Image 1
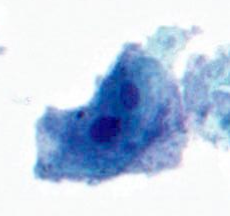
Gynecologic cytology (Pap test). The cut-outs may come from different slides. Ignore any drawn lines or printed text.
Interpretation: shift in flora suggestive of bacterial vaginosis.
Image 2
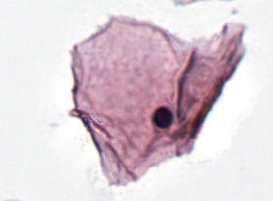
The finding here is superficial squamous cell(s).
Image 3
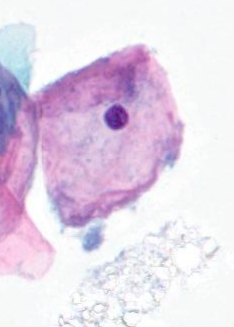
Intermediate squamous cell(s). Category: normal cellular component.
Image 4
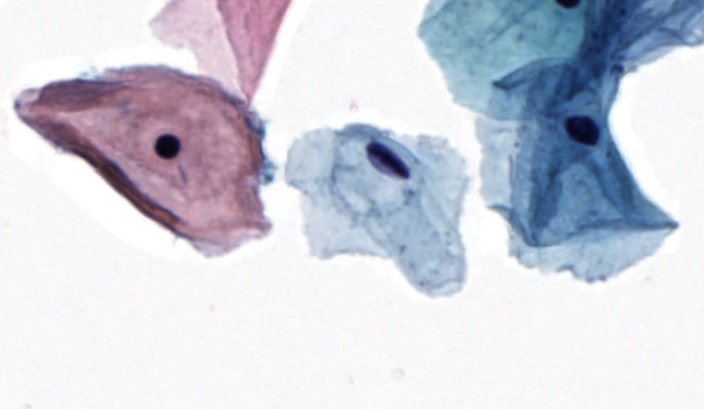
This shows superficial squamous cell(s).
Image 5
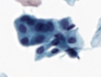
Interpretation: squamous metaplasia.